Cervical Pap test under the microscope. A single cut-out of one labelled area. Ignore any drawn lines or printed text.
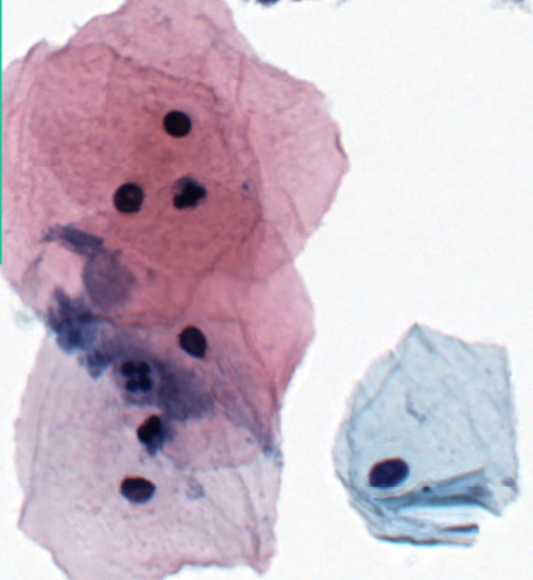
{"finding": "superficial squamous cell(s)", "category": "normal cellular component"}